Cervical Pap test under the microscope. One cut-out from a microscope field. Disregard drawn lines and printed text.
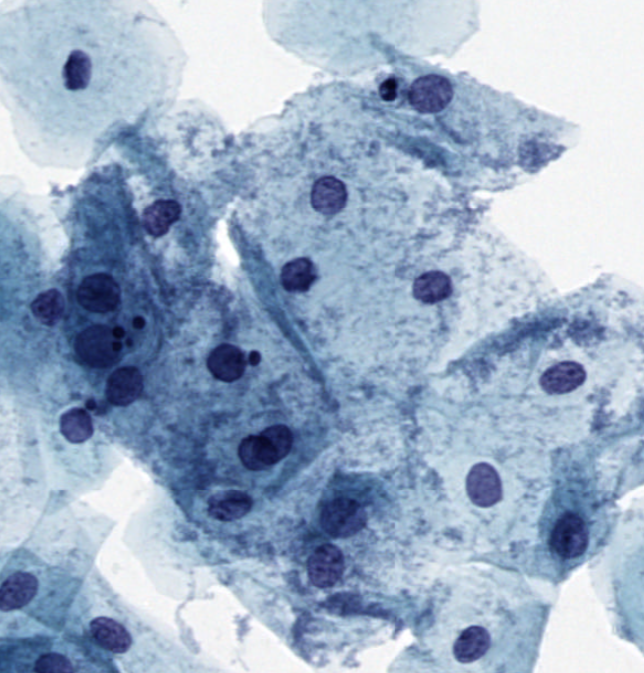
Seen here: intermediate squamous cell(s) (category: normal cellular component).